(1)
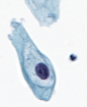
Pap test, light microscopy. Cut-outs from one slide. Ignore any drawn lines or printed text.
Interpretation: low-grade squamous intraepithelial lesion (LSIL).
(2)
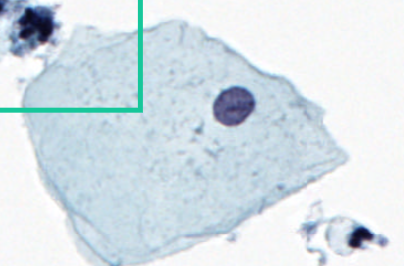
This shows intermediate squamous cell(s).
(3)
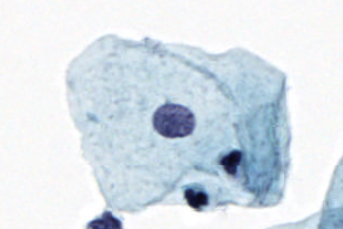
Read as intermediate squamous cell(s).
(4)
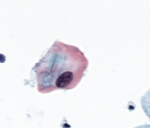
This shows low-grade squamous intraepithelial lesion (LSIL).
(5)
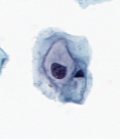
Low-grade squamous intraepithelial lesion (LSIL). Category: epithelial cell abnormality, squamous.
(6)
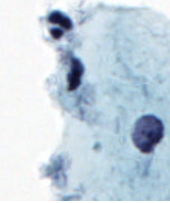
Seen here: intermediate squamous cell(s) (category: normal cellular component).
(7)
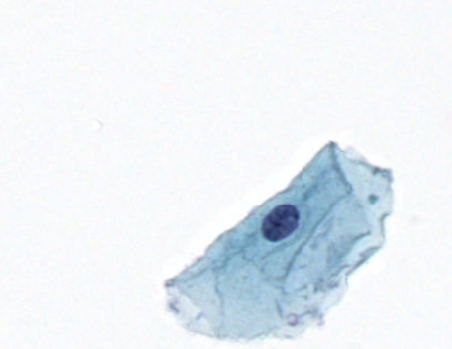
Read as intermediate squamous cell(s).
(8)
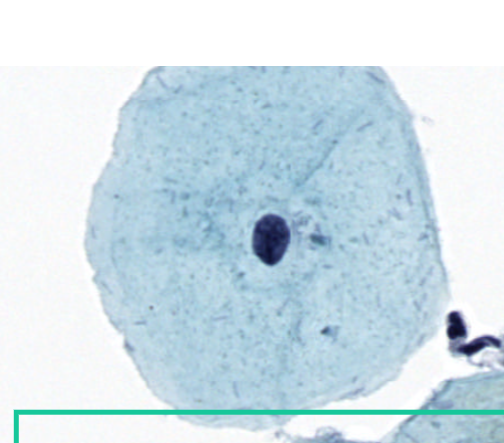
This shows intermediate squamous cell(s).